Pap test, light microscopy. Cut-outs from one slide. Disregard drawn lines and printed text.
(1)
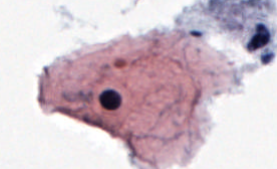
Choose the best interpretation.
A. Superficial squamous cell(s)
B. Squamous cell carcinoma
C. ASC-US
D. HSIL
A. Superficial squamous cell(s)
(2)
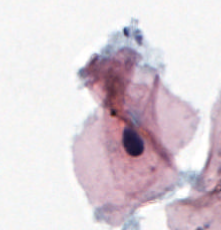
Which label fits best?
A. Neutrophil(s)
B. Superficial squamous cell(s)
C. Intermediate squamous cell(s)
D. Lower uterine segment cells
B. Superficial squamous cell(s)
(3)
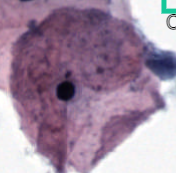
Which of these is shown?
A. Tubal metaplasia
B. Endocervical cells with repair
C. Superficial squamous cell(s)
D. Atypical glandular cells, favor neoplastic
C. Superficial squamous cell(s)